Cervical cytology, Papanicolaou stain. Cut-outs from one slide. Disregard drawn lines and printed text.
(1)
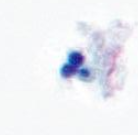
This shows neutrophil(s).
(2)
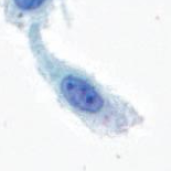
Endocervical glandular cell(s).
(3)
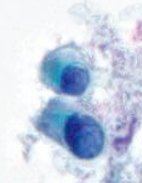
Endocervical glandular cell(s). Category: normal cellular component.
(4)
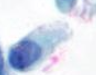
Seen here: endocervical glandular cell(s) (category: normal cellular component).
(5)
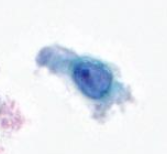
Seen here: endocervical glandular cell(s) (category: normal cellular component).
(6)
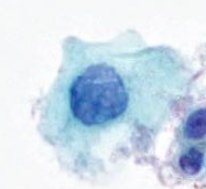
Low-grade squamous intraepithelial lesion (LSIL).